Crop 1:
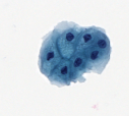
Papanicolaou-stained cervical cytology.
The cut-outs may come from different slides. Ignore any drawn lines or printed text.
The finding here is parabasal cell(s).
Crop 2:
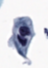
Interpretation: low-grade squamous intraepithelial lesion (LSIL).
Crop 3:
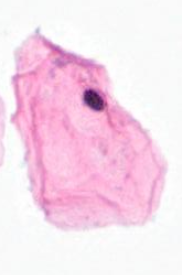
Interpretation: superficial squamous cell(s).